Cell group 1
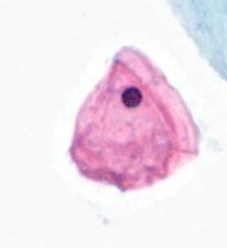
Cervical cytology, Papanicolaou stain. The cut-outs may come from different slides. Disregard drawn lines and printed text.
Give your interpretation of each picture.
The finding here is superficial squamous cell(s).
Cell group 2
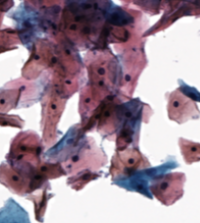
Read as fungal organisms morphologically consistent with Candida spp.
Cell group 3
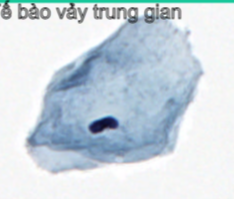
Interpretation: superficial squamous cell(s).
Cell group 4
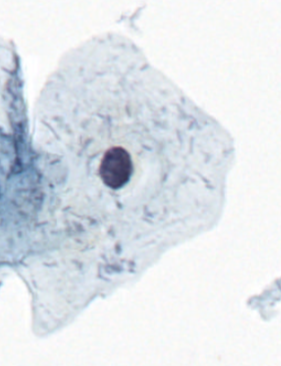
The finding here is intermediate squamous cell(s).
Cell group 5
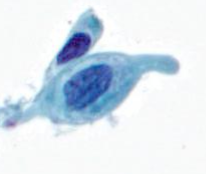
HSIL. Category: epithelial cell abnormality, squamous.